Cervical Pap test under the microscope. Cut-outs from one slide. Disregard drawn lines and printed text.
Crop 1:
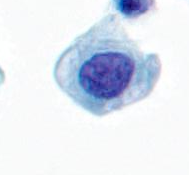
{"finding": "HSIL", "category": "epithelial cell abnormality, squamous"}
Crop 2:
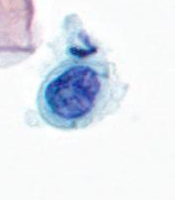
{"finding": "HSIL", "category": "epithelial cell abnormality, squamous"}
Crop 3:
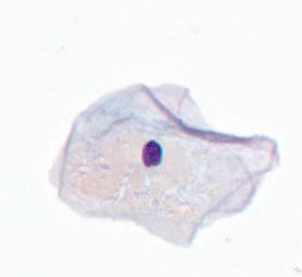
{"finding": "superficial squamous cell(s)", "category": "normal cellular component"}